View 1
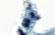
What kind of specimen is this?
Papanicolaou-stained cervical cytology.
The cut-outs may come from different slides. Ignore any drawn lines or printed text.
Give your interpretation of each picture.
Interpretation: neutrophil(s).
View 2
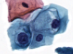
Low-grade squamous intraepithelial lesion (LSIL).